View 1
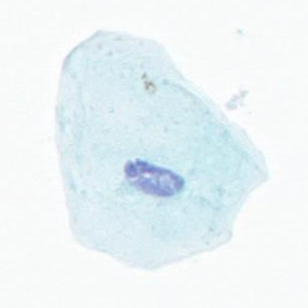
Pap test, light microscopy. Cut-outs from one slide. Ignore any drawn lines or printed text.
{"finding": "intermediate squamous cell(s)", "category": "normal cellular component"}
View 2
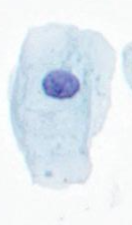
{"finding": "intermediate squamous cell(s)", "category": "normal cellular component"}
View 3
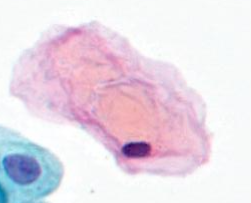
{"finding": "superficial squamous cell(s)", "category": "normal cellular component"}
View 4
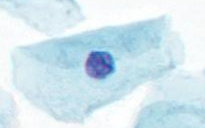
{"finding": "intermediate squamous cell(s)", "category": "normal cellular component"}
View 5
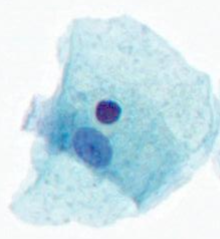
{"finding": "superficial squamous cell(s)", "category": "normal cellular component"}
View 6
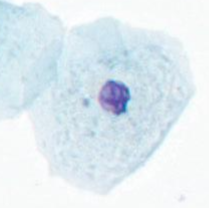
{"finding": "intermediate squamous cell(s)", "category": "normal cellular component"}
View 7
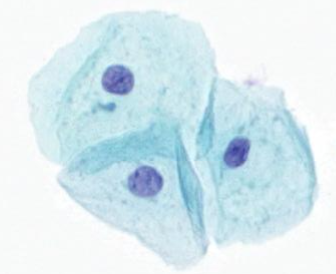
{"finding": "intermediate squamous cell(s)", "category": "normal cellular component"}
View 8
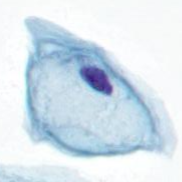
{"finding": "superficial squamous cell(s)", "category": "normal cellular component"}